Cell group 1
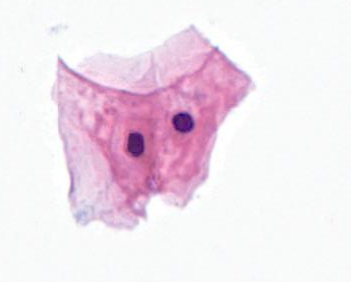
Papanicolaou-stained cervical cytology.
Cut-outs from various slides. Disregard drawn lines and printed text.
Finding: superficial squamous cell(s)
Category: normal cellular component
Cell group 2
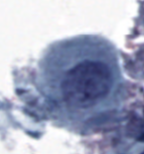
Finding: squamous metaplasia
Category: non-neoplastic finding
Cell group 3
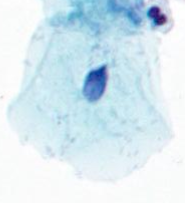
Finding: intermediate squamous cell(s)
Category: normal cellular component
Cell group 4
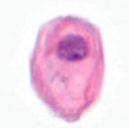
Finding: superficial squamous cell(s)
Category: normal cellular component